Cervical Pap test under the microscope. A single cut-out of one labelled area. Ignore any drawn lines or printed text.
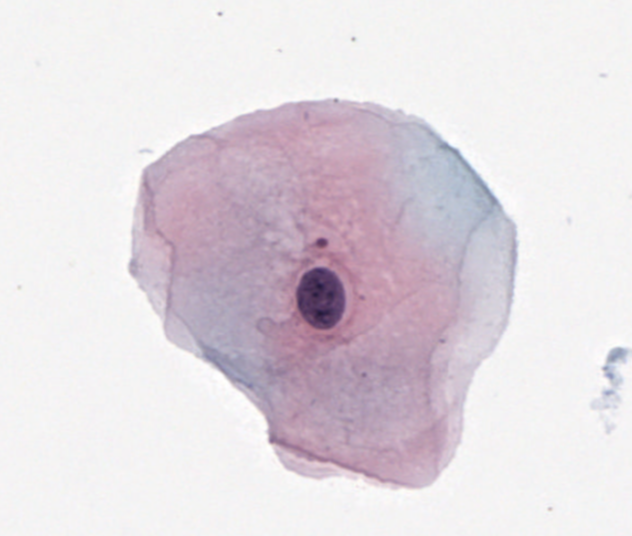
Intermediate squamous cell(s).